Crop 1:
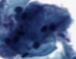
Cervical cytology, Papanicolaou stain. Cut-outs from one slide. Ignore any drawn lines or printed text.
{"finding": "Gardnerella vaginalis", "category": "organism"}
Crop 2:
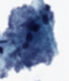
{"finding": "Gardnerella vaginalis", "category": "organism"}
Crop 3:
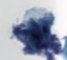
{"finding": "Gardnerella vaginalis", "category": "organism"}